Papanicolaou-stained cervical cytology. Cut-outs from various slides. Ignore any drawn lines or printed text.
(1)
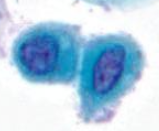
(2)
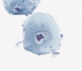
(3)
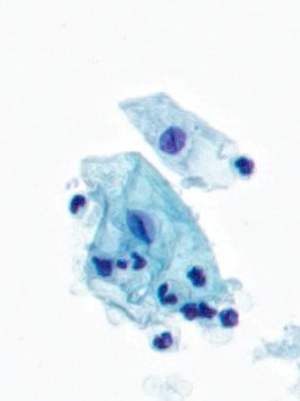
Image 1: ASC-H
Image 2: squamous cell(s) with a perinuclear halo
Image 3: intermediate squamous cell(s)